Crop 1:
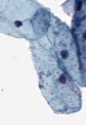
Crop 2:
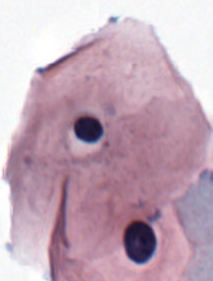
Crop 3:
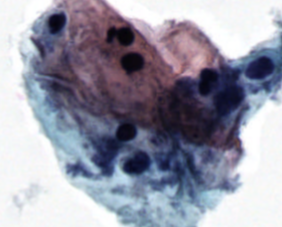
Pap test, light microscopy.
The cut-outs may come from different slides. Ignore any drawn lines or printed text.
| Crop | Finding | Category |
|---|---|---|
| 1 | intermediate squamous cell(s) | normal cellular component |
| 2 | superficial squamous cell(s) | normal cellular component |
| 3 | superficial squamous cell(s) | normal cellular component |